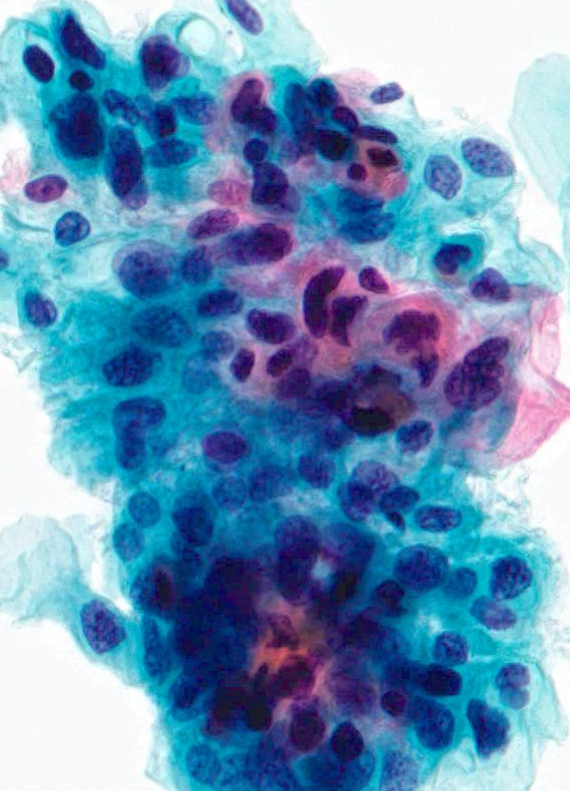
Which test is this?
Papanicolaou-stained cervical cytology.
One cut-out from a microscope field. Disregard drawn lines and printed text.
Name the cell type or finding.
Interpretation: HSIL.